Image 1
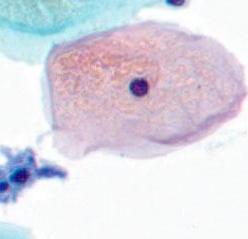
Gynecologic cytology (Pap test).
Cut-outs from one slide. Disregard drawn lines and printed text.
Seen here: superficial squamous cell(s) (category: normal cellular component).
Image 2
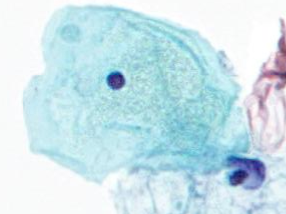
Interpretation: superficial squamous cell(s).
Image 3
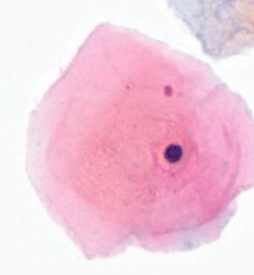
Superficial squamous cell(s). Category: normal cellular component.
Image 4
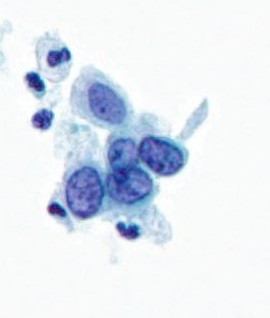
High-grade squamous intraepithelial lesion (HSIL). Category: epithelial cell abnormality, squamous.
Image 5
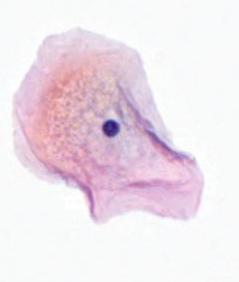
Read as superficial squamous cell(s).